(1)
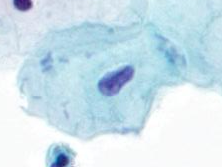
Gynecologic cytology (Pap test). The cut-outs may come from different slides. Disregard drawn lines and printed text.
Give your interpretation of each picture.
This shows intermediate squamous cell(s).
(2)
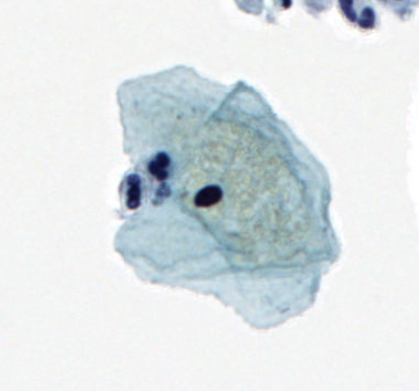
Superficial squamous cell(s).
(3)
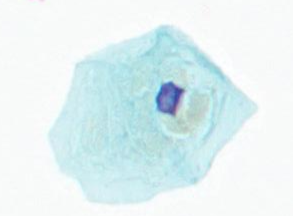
This shows intermediate squamous cell(s).
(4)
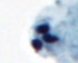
Polymorphonuclear neutrophil(s).
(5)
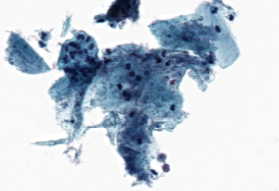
This shows Gardnerella vaginalis (shift in flora suggestive of bacterial vaginosis).